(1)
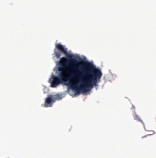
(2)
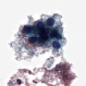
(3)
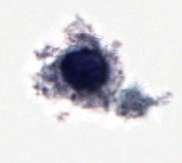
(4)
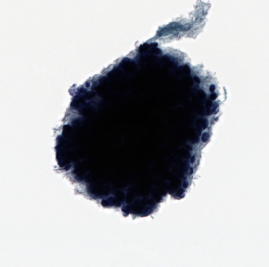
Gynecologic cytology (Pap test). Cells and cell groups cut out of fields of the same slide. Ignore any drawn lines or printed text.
Image 1: high-grade squamous intraepithelial lesion (HSIL)
Image 2: high-grade squamous intraepithelial lesion (HSIL)
Image 3: high-grade squamous intraepithelial lesion (HSIL)
Image 4: high-grade squamous intraepithelial lesion (HSIL)